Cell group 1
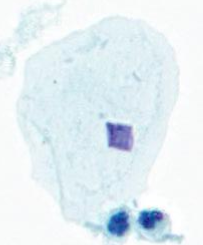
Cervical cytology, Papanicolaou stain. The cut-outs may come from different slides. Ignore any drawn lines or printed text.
Intermediate squamous cell(s).
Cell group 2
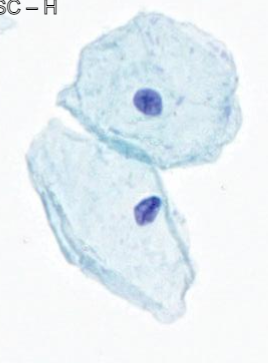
Intermediate squamous cell(s).
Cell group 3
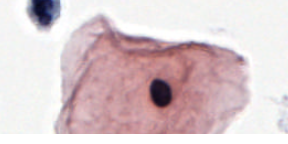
This shows intermediate squamous cell(s).
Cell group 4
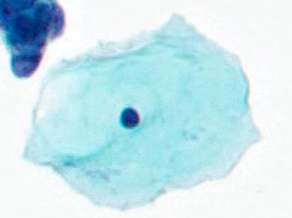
The finding here is superficial squamous cell(s).
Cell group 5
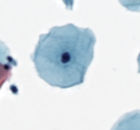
The finding here is intermediate squamous cell(s).